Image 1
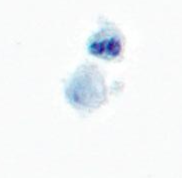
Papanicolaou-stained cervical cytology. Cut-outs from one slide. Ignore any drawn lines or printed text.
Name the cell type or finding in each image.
Read as Trichomonas vaginalis.
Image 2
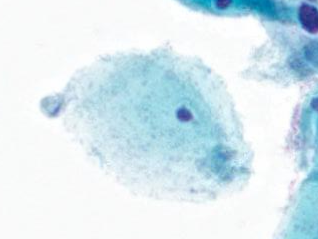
Read as Trichomonas vaginalis.
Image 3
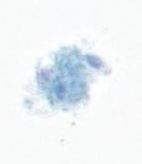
Trichomonas vaginalis. Category: organism.